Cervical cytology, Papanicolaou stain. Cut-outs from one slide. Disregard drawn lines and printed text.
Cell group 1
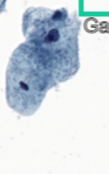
{"finding": "Gardnerella vaginalis", "category": "organism"}
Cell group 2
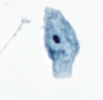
{"finding": "superficial squamous cell(s)", "category": "normal cellular component"}
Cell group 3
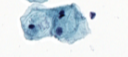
{"finding": "intermediate squamous cell(s)", "category": "normal cellular component"}
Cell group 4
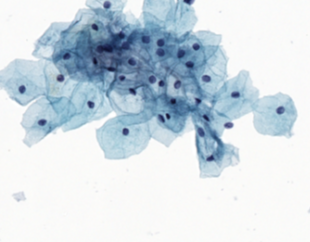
{"finding": "intermediate squamous cell(s)", "category": "normal cellular component"}
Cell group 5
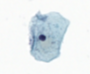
{"finding": "superficial squamous cell(s)", "category": "normal cellular component"}